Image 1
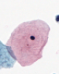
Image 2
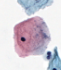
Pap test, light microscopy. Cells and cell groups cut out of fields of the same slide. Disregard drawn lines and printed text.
Image 1: superficial squamous cell(s)
Image 2: superficial squamous cell(s)